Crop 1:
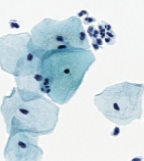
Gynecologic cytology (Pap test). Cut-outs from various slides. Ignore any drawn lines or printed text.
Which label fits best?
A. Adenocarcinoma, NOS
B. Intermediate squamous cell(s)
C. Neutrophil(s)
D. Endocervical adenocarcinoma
B. Intermediate squamous cell(s)
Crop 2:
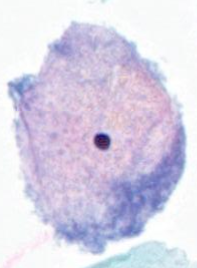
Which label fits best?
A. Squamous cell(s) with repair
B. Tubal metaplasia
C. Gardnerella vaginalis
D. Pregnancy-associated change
C. Gardnerella vaginalis